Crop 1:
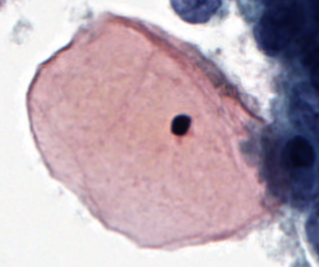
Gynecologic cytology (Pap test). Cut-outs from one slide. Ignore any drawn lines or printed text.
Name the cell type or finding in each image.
Interpretation: superficial squamous cell(s).
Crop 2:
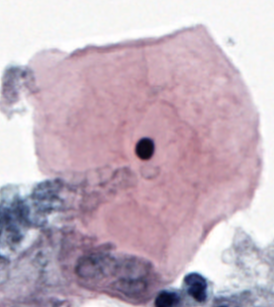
Read as superficial squamous cell(s).
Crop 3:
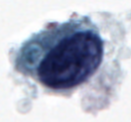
Seen here: HSIL (category: epithelial cell abnormality, squamous).
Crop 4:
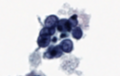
Read as endometrial cells.